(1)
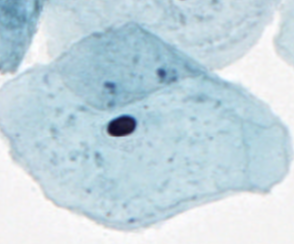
Gynecologic cytology (Pap test).
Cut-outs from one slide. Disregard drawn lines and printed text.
Finding: superficial squamous cell(s)
Category: normal cellular component
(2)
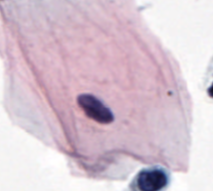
Finding: superficial squamous cell(s)
Category: normal cellular component
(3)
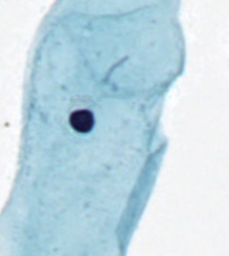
Finding: superficial squamous cell(s)
Category: normal cellular component
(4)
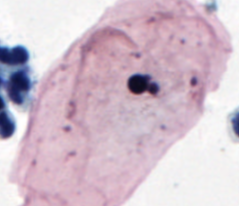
Finding: superficial squamous cell(s)
Category: normal cellular component
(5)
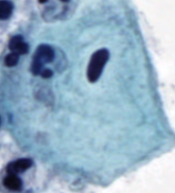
Finding: superficial squamous cell(s)
Category: normal cellular component
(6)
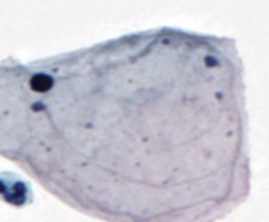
Finding: superficial squamous cell(s)
Category: normal cellular component